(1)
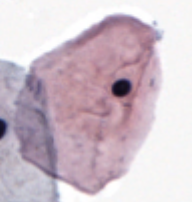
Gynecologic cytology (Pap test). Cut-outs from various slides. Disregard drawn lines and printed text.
Finding: superficial squamous cell(s)
Category: normal cellular component
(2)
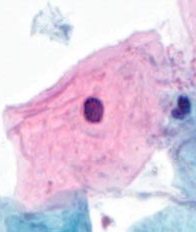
Finding: superficial squamous cell(s)
Category: normal cellular component